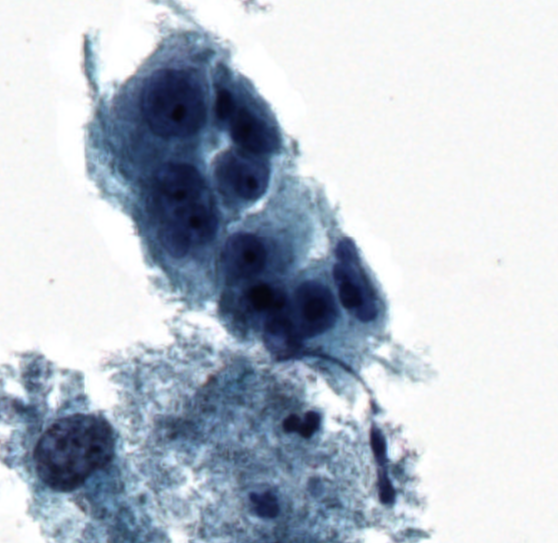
Papanicolaou-stained cervical cytology.
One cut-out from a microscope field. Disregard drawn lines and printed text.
Finding: atypical endocervical cells, not otherwise specified
Category: epithelial cell abnormality, glandular